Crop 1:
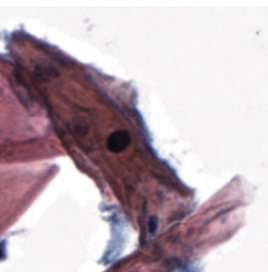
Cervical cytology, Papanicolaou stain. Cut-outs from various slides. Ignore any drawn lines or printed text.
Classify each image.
This shows superficial squamous cell(s).
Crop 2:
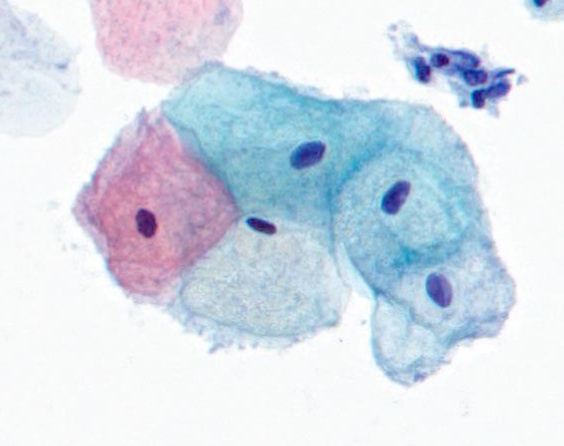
Intermediate squamous cell(s). Category: normal cellular component.
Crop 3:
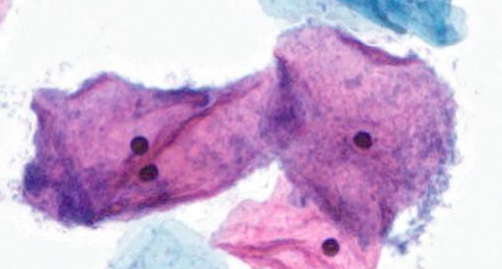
Shift in flora suggestive of bacterial vaginosis. Category: organism.
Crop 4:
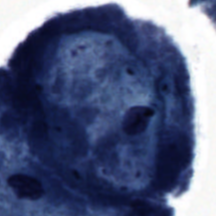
Seen here: shift in flora suggestive of bacterial vaginosis (category: organism).
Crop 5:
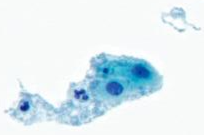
Seen here: squamous metaplasia (category: non-neoplastic finding).
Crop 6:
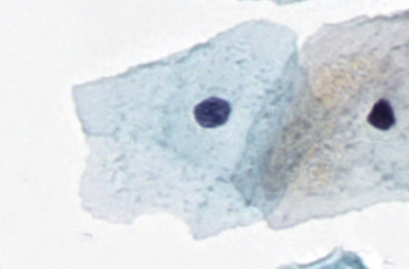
Intermediate squamous cell(s).